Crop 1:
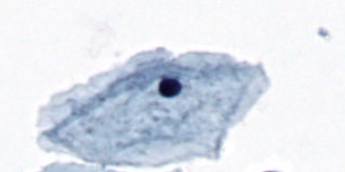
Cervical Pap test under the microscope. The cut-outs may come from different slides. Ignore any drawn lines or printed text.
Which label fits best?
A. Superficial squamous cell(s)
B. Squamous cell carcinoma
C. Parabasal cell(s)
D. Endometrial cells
A. Superficial squamous cell(s)
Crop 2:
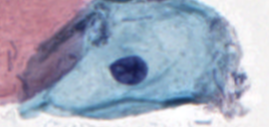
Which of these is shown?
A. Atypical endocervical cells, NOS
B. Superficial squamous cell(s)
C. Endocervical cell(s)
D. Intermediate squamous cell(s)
D. Intermediate squamous cell(s)
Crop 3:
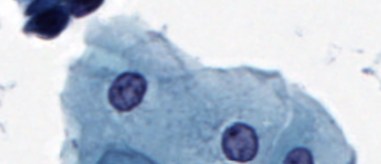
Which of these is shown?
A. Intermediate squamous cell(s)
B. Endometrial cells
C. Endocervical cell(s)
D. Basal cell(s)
A. Intermediate squamous cell(s)